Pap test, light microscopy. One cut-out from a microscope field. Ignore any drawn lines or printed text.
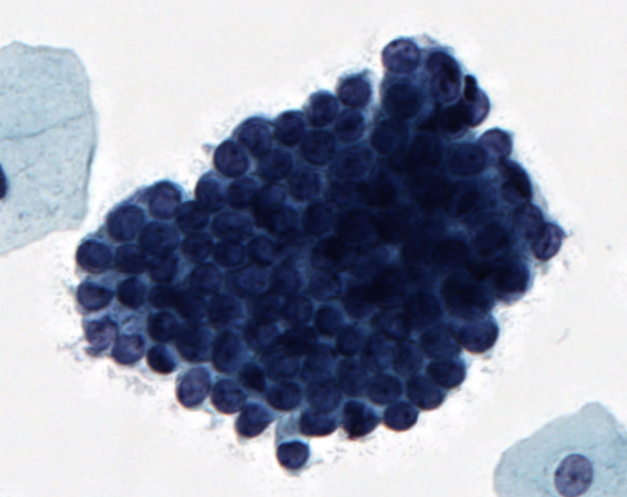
Endocervical cell(s).